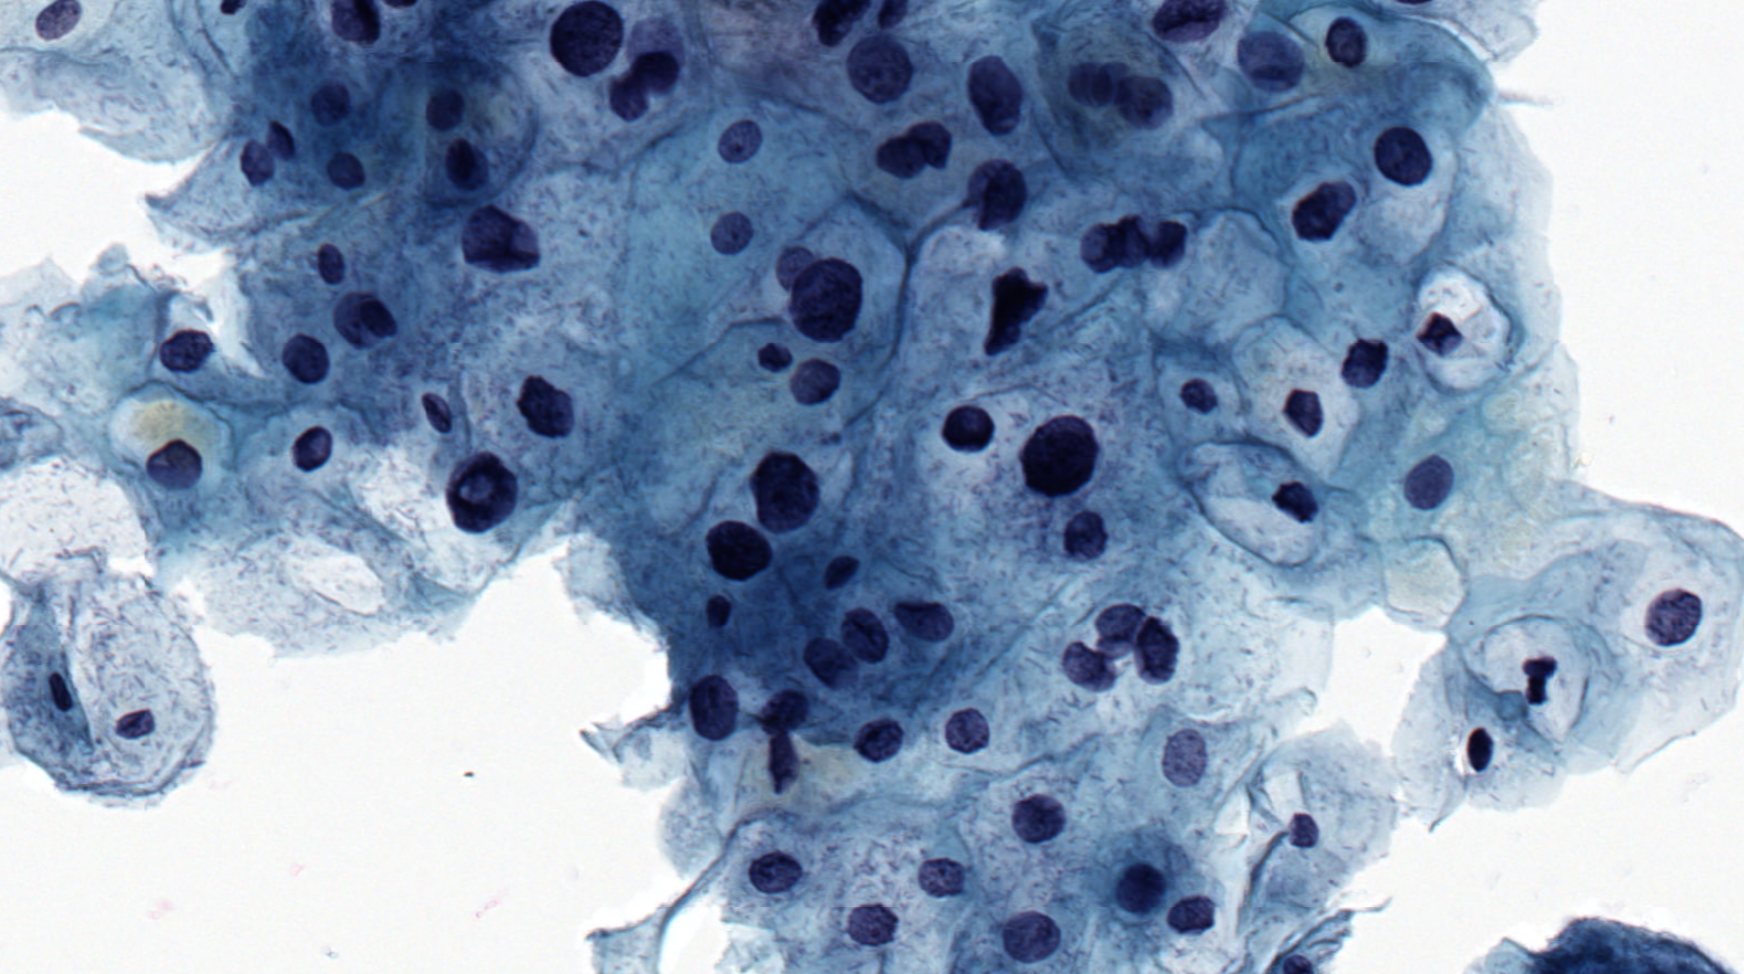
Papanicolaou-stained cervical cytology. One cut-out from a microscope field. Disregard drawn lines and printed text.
This shows low-grade squamous intraepithelial lesion (LSIL).